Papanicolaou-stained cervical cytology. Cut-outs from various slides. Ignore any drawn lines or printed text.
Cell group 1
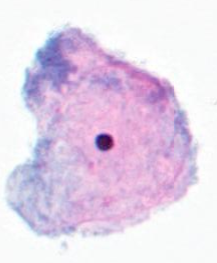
Gardnerella vaginalis (shift in flora suggestive of bacterial vaginosis). Category: organism.
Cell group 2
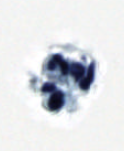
Polymorphonuclear neutrophil(s).
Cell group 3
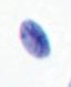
Read as lymphocyte(s).
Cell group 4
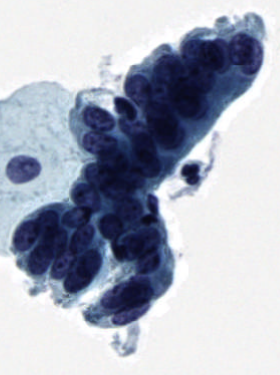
The finding here is endocervical cell(s).
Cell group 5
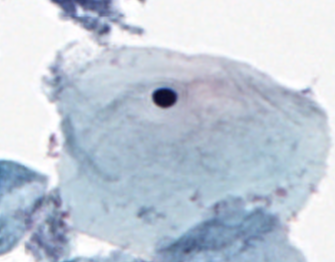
Superficial squamous cell(s).
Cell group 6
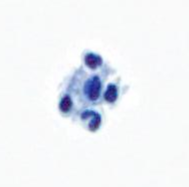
The finding here is polymorphonuclear neutrophil(s).